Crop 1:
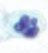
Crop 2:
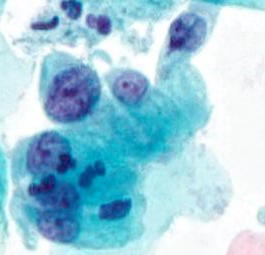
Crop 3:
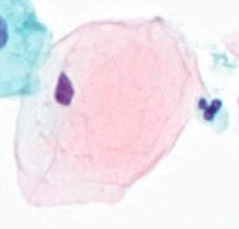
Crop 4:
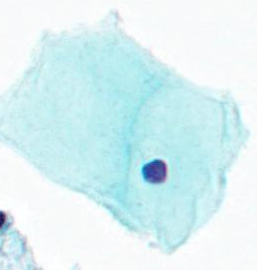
Cervical Pap test under the microscope.
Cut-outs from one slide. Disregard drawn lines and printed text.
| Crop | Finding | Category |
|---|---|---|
| 1 | neutrophil(s) | - |
| 2 | endocervical cells with repair | non-neoplastic finding |
| 3 | superficial squamous cell(s) | normal cellular component |
| 4 | superficial squamous cell(s) | normal cellular component |